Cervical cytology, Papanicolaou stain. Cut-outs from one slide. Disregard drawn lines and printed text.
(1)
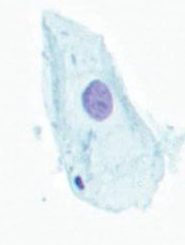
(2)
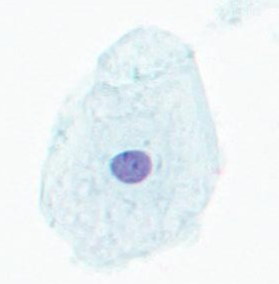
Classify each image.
Image 1: intermediate squamous cell(s)
Image 2: intermediate squamous cell(s)